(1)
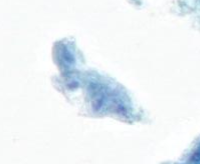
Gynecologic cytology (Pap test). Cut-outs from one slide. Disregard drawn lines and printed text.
The finding here is Trichomonas vaginalis.
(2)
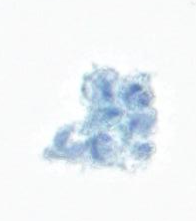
This shows Trichomonas vaginalis.
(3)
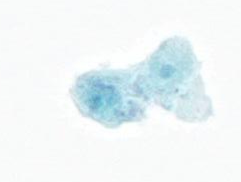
Trichomonas vaginalis.
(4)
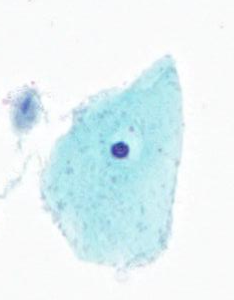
Seen here: superficial squamous cell(s) (category: normal cellular component).
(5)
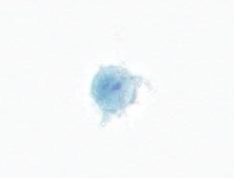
Read as Trichomonas vaginalis.
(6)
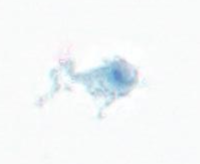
Read as Trichomonas vaginalis.